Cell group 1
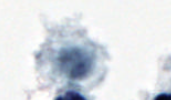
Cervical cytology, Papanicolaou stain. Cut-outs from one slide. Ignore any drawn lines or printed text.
Interpretation: Trichomonas vaginalis.
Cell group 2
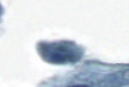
This shows Trichomonas vaginalis.
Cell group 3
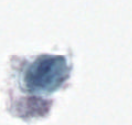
This shows Trichomonas vaginalis.
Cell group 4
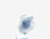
Read as Trichomonas vaginalis.